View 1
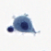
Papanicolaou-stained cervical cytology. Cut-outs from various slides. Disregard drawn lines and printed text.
{"finding": "squamous metaplasia", "category": "non-neoplastic finding"}
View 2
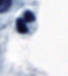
{"finding": "neutrophil(s)"}
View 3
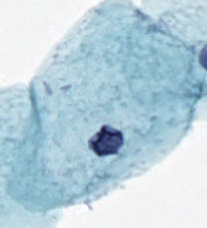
{"finding": "intermediate squamous cell(s)", "category": "normal cellular component"}
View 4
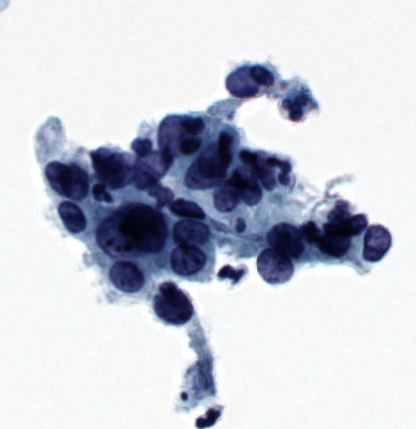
{"finding": "ASC-H", "category": "epithelial cell abnormality, squamous"}
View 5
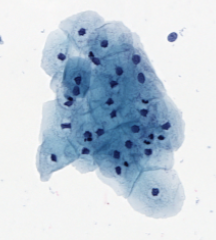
{"finding": "intermediate squamous cell(s)", "category": "normal cellular component"}
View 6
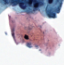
{"finding": "superficial squamous cell(s)", "category": "normal cellular component"}
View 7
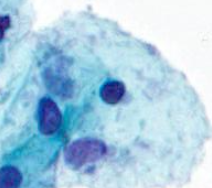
{"finding": "Gardnerella vaginalis", "category": "organism"}
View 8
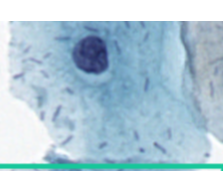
{"finding": "intermediate squamous cell(s)", "category": "normal cellular component"}